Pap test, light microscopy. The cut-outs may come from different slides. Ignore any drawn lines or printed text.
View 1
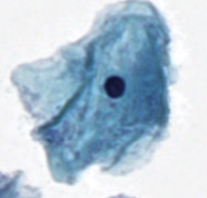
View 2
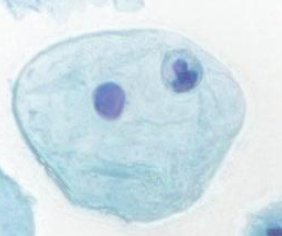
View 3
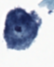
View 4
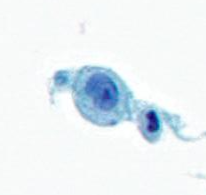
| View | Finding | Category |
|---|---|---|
| 1 | superficial squamous cell(s) | normal cellular component |
| 2 | intermediate squamous cell(s) | normal cellular component |
| 3 | shift in flora suggestive of bacterial vaginosis | organism |
| 4 | parabasal cell(s) | normal cellular component |